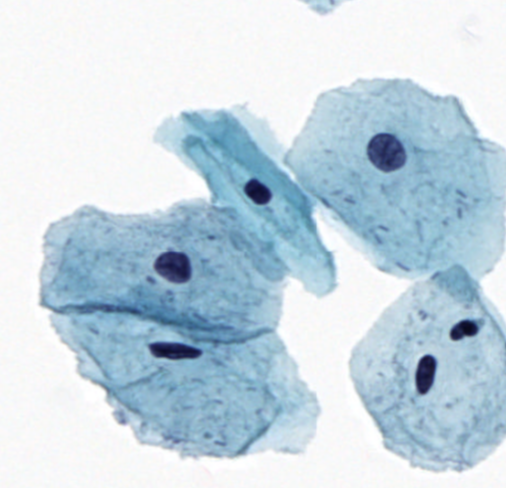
Gynecologic cytology (Pap test).
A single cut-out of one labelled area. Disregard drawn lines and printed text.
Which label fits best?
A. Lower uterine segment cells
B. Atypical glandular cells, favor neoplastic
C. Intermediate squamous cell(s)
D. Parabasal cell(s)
C. Intermediate squamous cell(s)